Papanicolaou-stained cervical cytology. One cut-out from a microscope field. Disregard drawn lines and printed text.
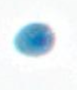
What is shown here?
Seen here: Trichomonas vaginalis (category: organism).